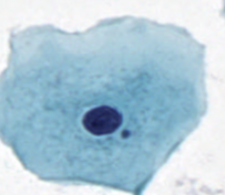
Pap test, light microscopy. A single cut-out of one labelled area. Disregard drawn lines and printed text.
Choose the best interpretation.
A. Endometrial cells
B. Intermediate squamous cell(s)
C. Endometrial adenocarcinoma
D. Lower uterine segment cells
B. Intermediate squamous cell(s)